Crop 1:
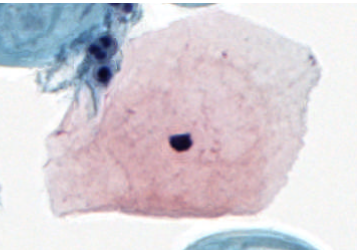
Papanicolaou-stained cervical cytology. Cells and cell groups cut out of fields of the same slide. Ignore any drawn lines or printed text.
Finding: superficial squamous cell(s)
Category: normal cellular component
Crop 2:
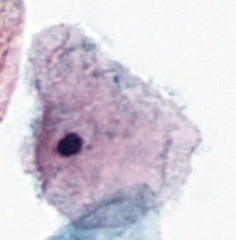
Finding: superficial squamous cell(s)
Category: normal cellular component
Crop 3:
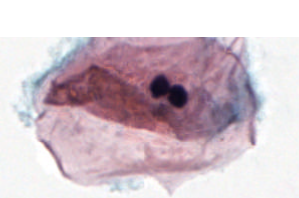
Finding: superficial squamous cell(s)
Category: normal cellular component